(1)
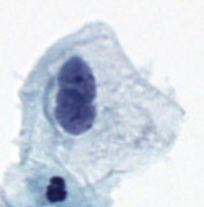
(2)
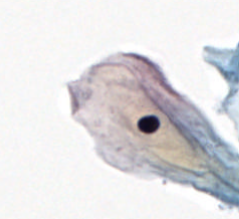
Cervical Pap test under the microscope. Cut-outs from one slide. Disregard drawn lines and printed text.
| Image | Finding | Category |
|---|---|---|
| 1 | LSIL | epithelial cell abnormality, squamous |
| 2 | superficial squamous cell(s) | normal cellular component |